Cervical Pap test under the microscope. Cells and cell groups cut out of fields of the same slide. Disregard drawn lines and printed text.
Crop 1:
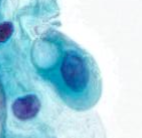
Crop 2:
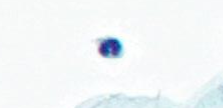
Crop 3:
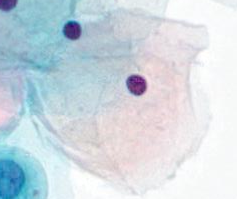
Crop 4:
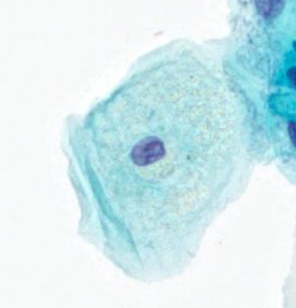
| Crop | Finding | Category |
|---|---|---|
| 1 | squamous metaplasia | non-neoplastic finding |
| 2 | neutrophil(s) | - |
| 3 | superficial squamous cell(s) | normal cellular component |
| 4 | intermediate squamous cell(s) | normal cellular component |